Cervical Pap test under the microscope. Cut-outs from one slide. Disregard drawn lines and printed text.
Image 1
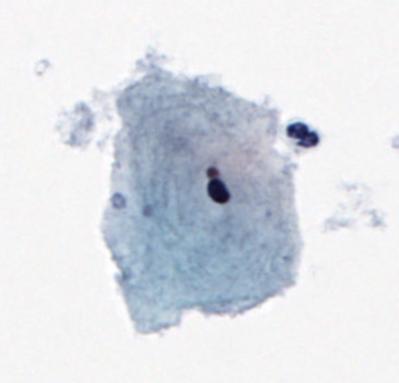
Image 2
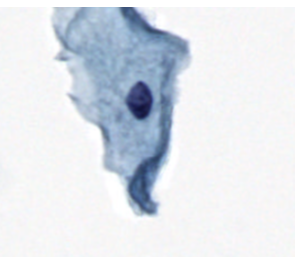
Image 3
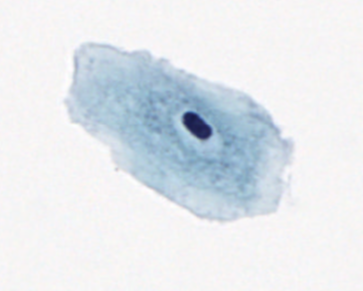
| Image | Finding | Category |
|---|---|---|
| 1 | superficial squamous cell(s) | normal cellular component |
| 2 | intermediate squamous cell(s) | normal cellular component |
| 3 | superficial squamous cell(s) | normal cellular component |